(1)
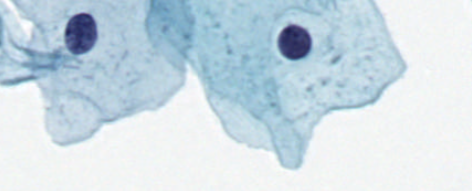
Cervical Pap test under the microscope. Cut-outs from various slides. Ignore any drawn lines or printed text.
{"finding": "intermediate squamous cell(s)", "category": "normal cellular component"}
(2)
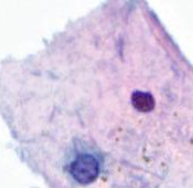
{"finding": "Gardnerella vaginalis", "category": "organism"}
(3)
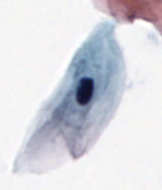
{"finding": "superficial squamous cell(s)", "category": "normal cellular component"}
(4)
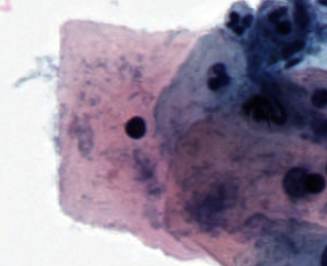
{"finding": "superficial squamous cell(s)", "category": "normal cellular component"}
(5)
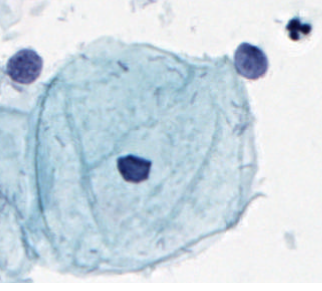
{"finding": "intermediate squamous cell(s)", "category": "normal cellular component"}